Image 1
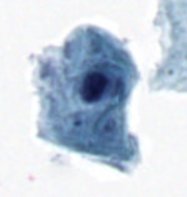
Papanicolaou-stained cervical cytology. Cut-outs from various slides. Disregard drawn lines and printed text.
Finding: superficial squamous cell(s)
Category: normal cellular component
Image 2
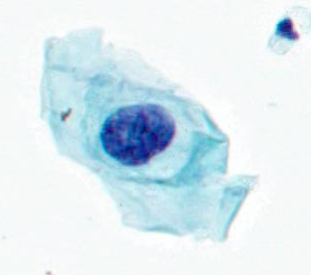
Finding: low-grade squamous intraepithelial lesion (LSIL)
Category: epithelial cell abnormality, squamous